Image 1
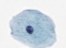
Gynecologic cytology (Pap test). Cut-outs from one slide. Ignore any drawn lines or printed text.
The finding here is intermediate squamous cell(s).
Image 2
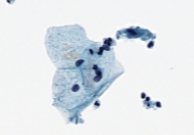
Seen here: superficial squamous cell(s) (category: normal cellular component).
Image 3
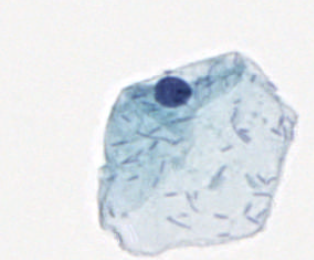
This shows intermediate squamous cell(s).
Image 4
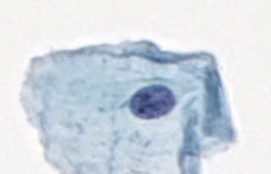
Intermediate squamous cell(s).